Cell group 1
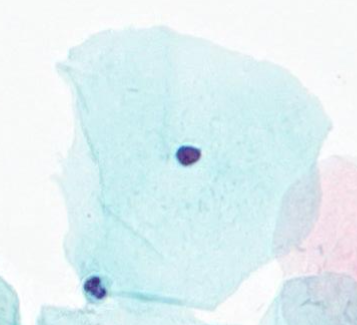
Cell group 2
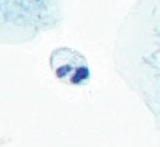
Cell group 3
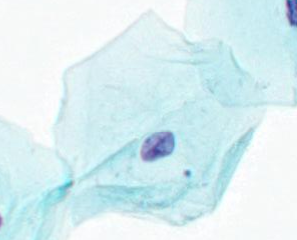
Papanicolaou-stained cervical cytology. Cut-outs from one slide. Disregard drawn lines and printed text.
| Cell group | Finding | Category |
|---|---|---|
| 1 | superficial squamous cell(s) | normal cellular component |
| 2 | neutrophil(s) | - |
| 3 | intermediate squamous cell(s) | normal cellular component |